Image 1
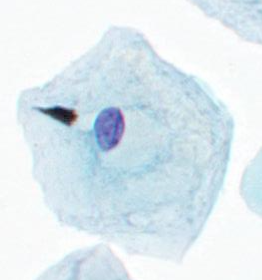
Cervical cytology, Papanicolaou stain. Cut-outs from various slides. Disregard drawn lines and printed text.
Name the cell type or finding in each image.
Read as intermediate squamous cell(s).
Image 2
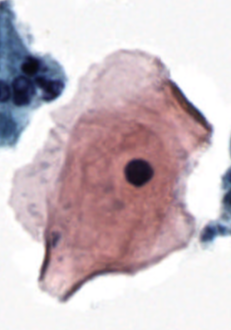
Interpretation: superficial squamous cell(s).
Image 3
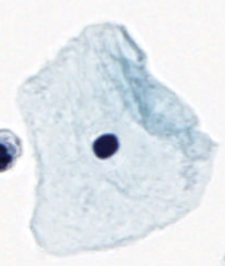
Seen here: superficial squamous cell(s) (category: normal cellular component).
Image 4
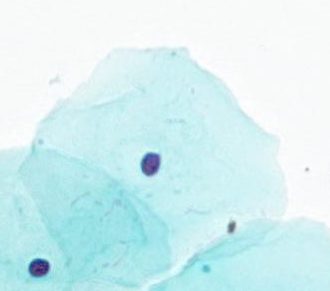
Superficial squamous cell(s). Category: normal cellular component.
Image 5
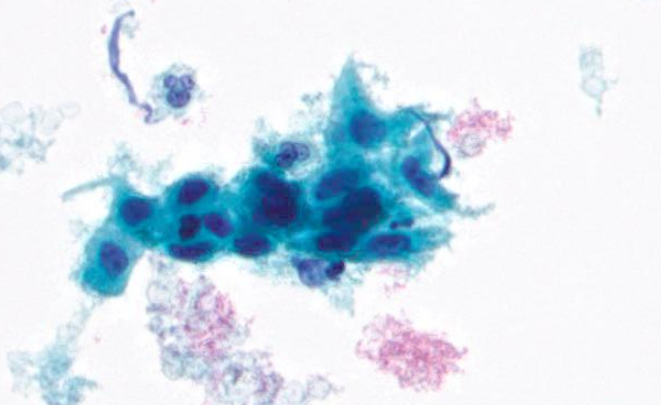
The finding here is ASC-H.